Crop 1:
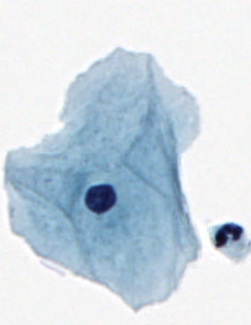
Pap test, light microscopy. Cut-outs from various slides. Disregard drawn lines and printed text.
Intermediate squamous cell(s).
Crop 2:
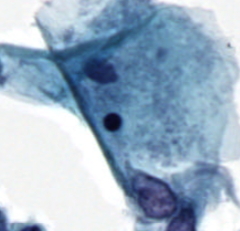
The finding here is superficial squamous cell(s).
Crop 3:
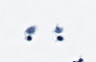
Trichomonas vaginalis. Category: organism.
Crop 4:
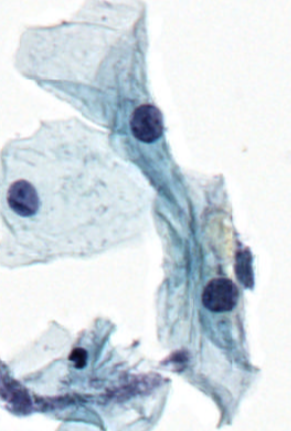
Intermediate squamous cell(s).
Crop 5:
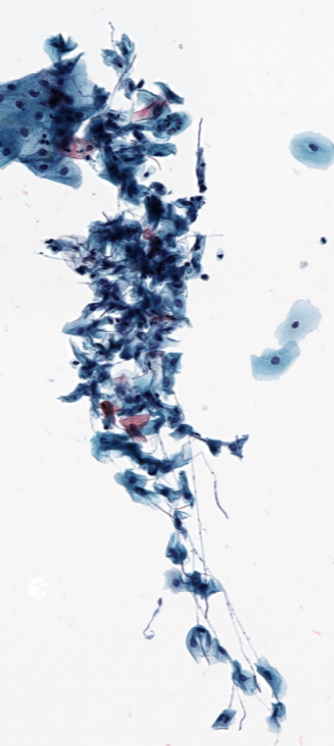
Read as fungal organisms morphologically consistent with Candida spp.